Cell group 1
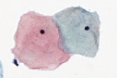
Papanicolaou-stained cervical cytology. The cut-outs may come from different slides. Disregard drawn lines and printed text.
Read as superficial squamous cell(s).
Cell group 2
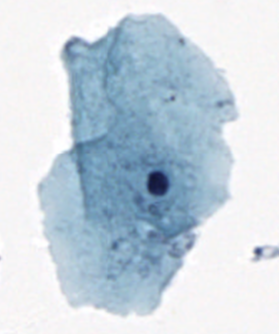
Superficial squamous cell(s).
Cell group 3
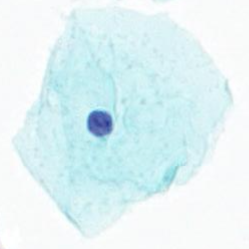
Interpretation: superficial squamous cell(s).
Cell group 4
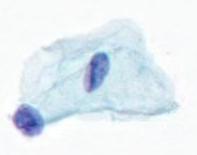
This shows intermediate squamous cell(s).
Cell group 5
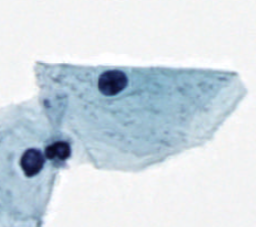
Seen here: intermediate squamous cell(s) (category: normal cellular component).
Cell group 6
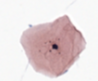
Read as superficial squamous cell(s).
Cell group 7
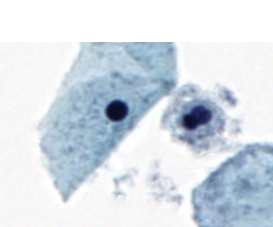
The finding here is superficial squamous cell(s).
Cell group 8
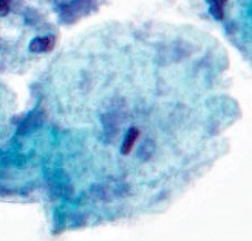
Read as superficial squamous cell(s).